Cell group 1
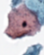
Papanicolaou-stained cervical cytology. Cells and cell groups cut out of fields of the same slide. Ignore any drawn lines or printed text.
Finding: superficial squamous cell(s)
Category: normal cellular component
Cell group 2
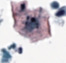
Finding: superficial squamous cell(s)
Category: normal cellular component
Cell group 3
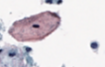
Finding: superficial squamous cell(s)
Category: normal cellular component
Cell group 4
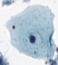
Finding: superficial squamous cell(s)
Category: normal cellular component
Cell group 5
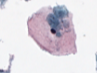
Finding: superficial squamous cell(s)
Category: normal cellular component